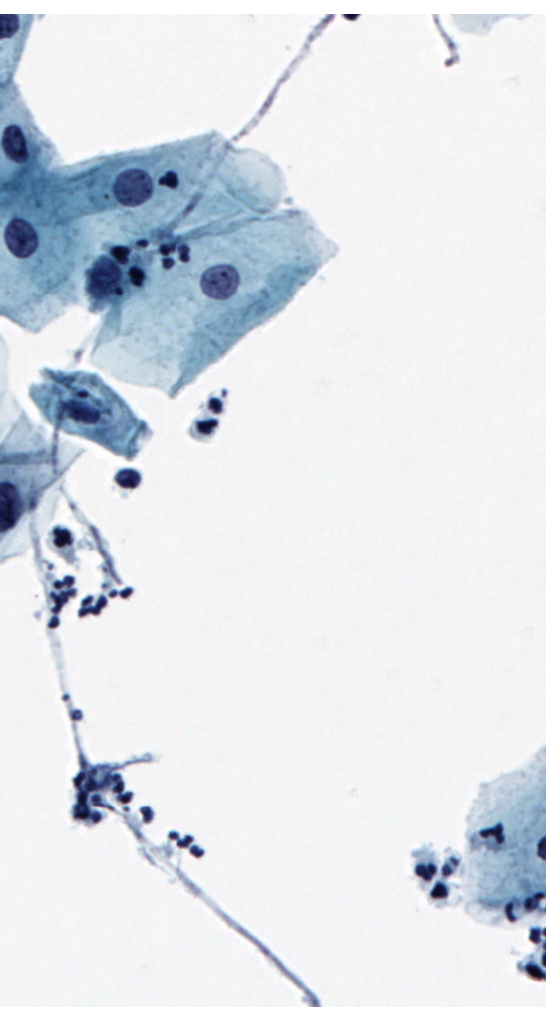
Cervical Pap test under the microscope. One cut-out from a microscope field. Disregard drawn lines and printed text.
Finding: Candida spp.
Category: organism